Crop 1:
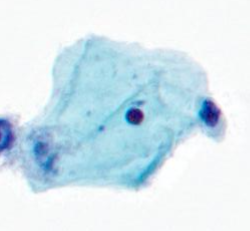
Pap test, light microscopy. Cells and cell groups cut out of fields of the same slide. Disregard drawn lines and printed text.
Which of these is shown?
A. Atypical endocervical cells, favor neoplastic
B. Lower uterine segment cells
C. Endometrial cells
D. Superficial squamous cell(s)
D. Superficial squamous cell(s)
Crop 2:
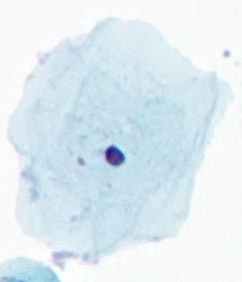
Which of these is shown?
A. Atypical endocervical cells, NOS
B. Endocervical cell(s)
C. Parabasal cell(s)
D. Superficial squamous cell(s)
D. Superficial squamous cell(s)